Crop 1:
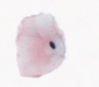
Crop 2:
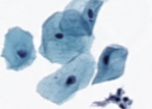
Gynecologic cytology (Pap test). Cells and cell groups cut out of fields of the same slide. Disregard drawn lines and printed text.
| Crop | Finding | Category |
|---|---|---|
| 1 | superficial squamous cell(s) | normal cellular component |
| 2 | intermediate squamous cell(s) | normal cellular component |